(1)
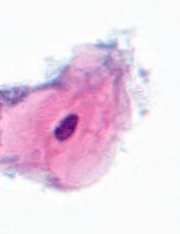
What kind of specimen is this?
Pap test, light microscopy.
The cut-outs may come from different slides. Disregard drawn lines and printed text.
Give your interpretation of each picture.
The finding here is superficial squamous cell(s).
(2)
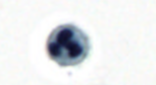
Interpretation: neutrophil(s).
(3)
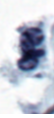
Neutrophil(s).
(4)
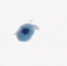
This shows parabasal cell(s).